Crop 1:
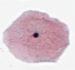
Gynecologic cytology (Pap test).
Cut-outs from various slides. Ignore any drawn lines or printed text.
{"finding": "superficial squamous cell(s)", "category": "normal cellular component"}
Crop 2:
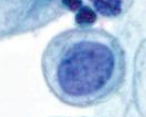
{"finding": "HSIL", "category": "epithelial cell abnormality, squamous"}
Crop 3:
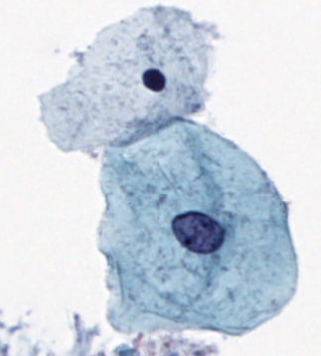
{"finding": "intermediate squamous cell(s)", "category": "normal cellular component"}
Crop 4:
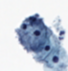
{"finding": "Gardnerella vaginalis", "category": "organism"}
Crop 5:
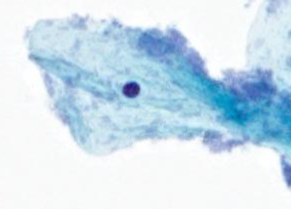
{"finding": "intermediate squamous cell(s)", "category": "normal cellular component"}
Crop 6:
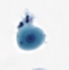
{"finding": "squamous metaplasia", "category": "non-neoplastic finding"}